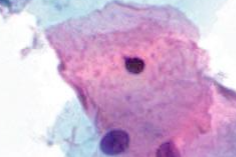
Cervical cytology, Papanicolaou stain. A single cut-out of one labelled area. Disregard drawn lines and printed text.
Superficial squamous cell(s). Category: normal cellular component.